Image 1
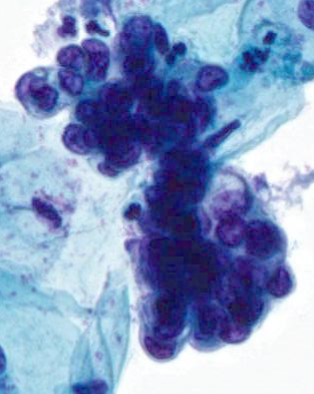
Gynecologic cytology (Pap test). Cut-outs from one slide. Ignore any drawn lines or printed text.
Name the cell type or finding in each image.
HSIL.
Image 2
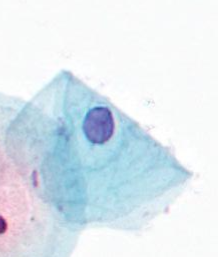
Read as intermediate squamous cell(s).
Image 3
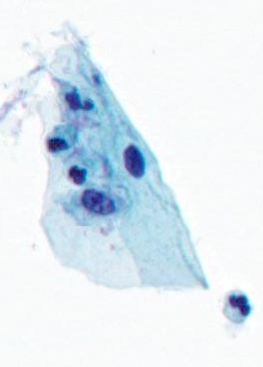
The finding here is intermediate squamous cell(s).